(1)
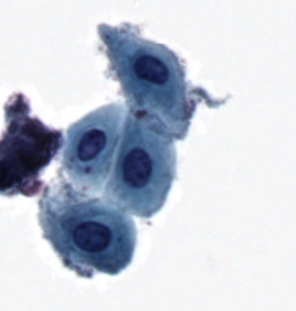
Cervical cytology, Papanicolaou stain.
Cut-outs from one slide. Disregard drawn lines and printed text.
Seen here: squamous metaplasia (category: non-neoplastic finding).
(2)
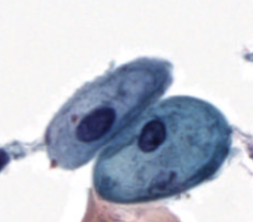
Read as atypical squamous cells of undetermined significance (ASC-US).